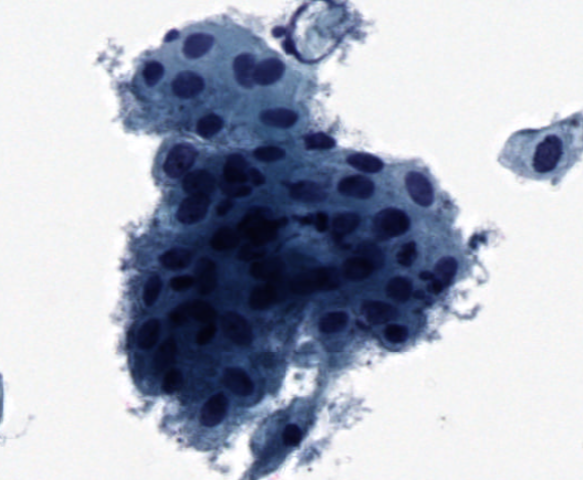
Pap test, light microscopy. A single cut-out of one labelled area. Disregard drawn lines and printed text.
{"finding": "parabasal cell(s)", "category": "normal cellular component"}